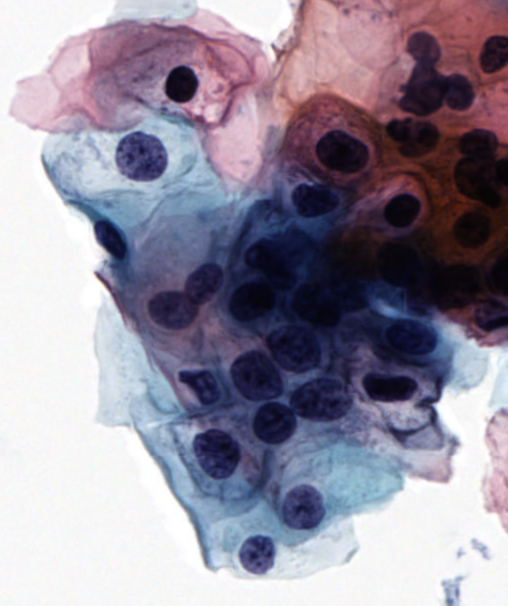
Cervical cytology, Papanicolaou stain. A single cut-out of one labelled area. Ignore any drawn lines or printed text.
Interpretation: LSIL.